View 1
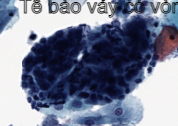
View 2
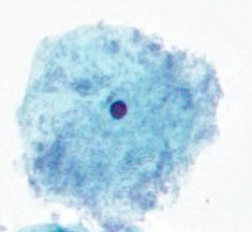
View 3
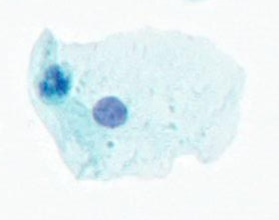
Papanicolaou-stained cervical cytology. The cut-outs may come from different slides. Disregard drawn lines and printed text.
View 1: endometrial cells
View 2: Gardnerella vaginalis
View 3: intermediate squamous cell(s)